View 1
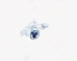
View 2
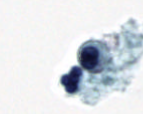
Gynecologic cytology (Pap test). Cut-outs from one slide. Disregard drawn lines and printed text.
View 1: polymorphonuclear neutrophil(s)
View 2: polymorphonuclear neutrophil(s)